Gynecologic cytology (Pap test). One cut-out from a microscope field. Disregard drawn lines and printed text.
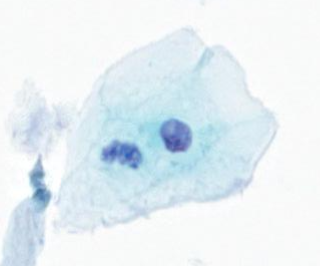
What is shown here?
Intermediate squamous cell(s). Category: normal cellular component.